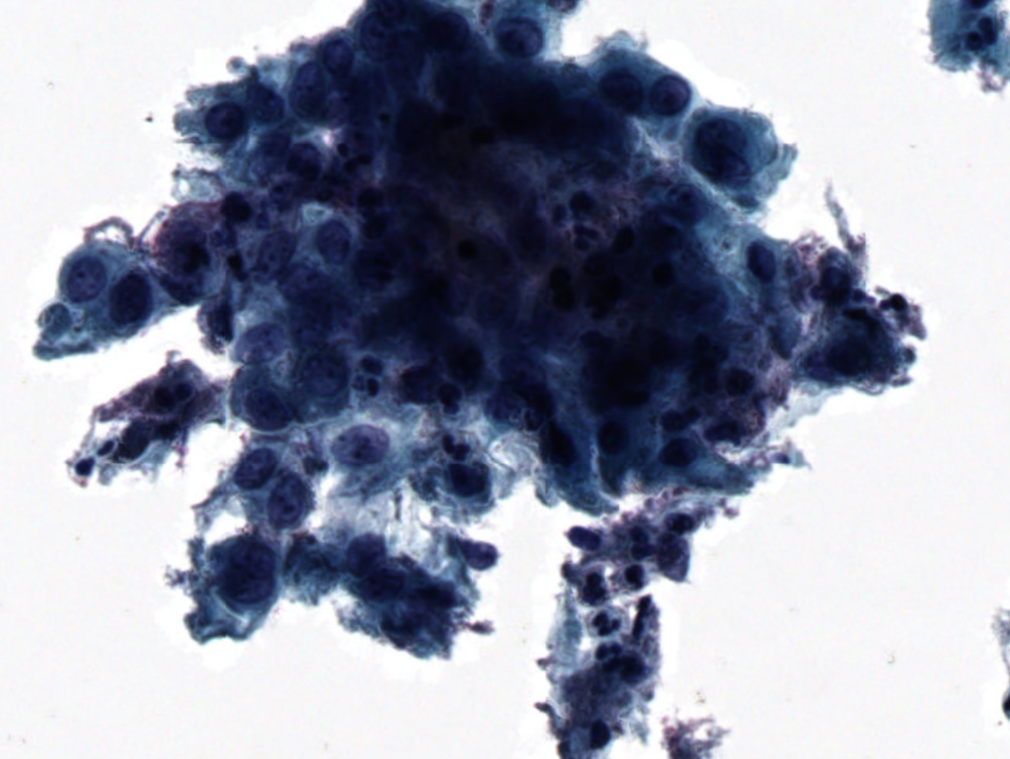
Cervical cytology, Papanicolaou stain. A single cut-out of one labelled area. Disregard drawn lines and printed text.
Read as squamous metaplasia.